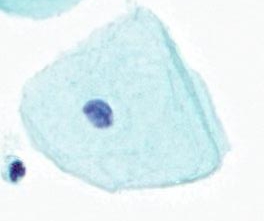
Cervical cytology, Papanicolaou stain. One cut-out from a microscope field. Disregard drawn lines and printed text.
{"finding": "intermediate squamous cell(s)", "category": "normal cellular component"}